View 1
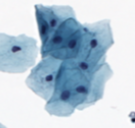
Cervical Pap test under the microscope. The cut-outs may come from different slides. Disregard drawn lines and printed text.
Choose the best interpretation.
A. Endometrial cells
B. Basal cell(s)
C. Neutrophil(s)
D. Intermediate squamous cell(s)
D. Intermediate squamous cell(s)
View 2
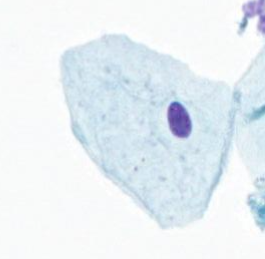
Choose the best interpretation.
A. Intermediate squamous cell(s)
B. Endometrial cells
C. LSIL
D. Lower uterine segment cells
A. Intermediate squamous cell(s)